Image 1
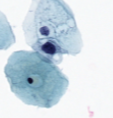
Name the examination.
Papanicolaou-stained cervical cytology.
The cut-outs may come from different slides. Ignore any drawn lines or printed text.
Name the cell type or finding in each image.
The finding here is atypical squamous cells of undetermined significance (ASC-US).
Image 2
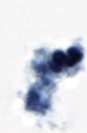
The finding here is neutrophil(s).
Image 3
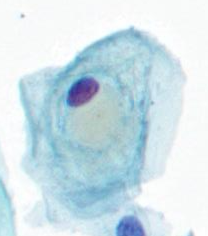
The finding here is intermediate squamous cell(s).
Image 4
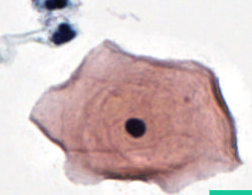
The finding here is superficial squamous cell(s).